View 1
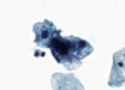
Papanicolaou-stained cervical cytology.
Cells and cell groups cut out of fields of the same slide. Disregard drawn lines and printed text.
Finding: low-grade squamous intraepithelial lesion (LSIL)
Category: epithelial cell abnormality, squamous
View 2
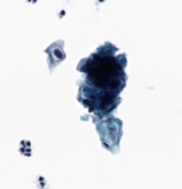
Finding: low-grade squamous intraepithelial lesion (LSIL)
Category: epithelial cell abnormality, squamous
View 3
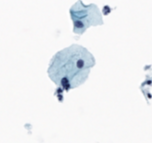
Finding: intermediate squamous cell(s)
Category: normal cellular component
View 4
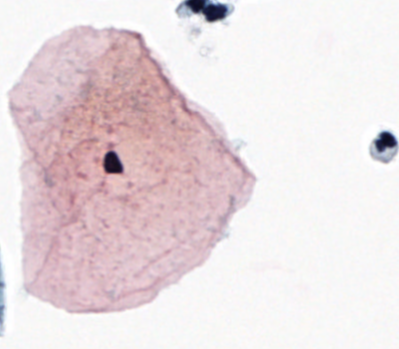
Finding: superficial squamous cell(s)
Category: normal cellular component
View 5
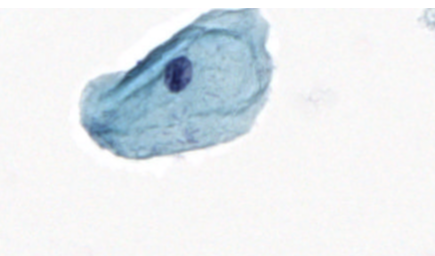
Finding: intermediate squamous cell(s)
Category: normal cellular component
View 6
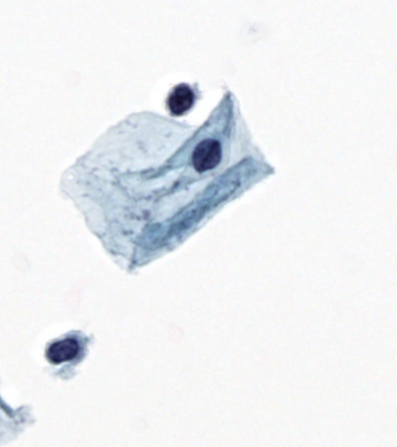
Finding: intermediate squamous cell(s)
Category: normal cellular component
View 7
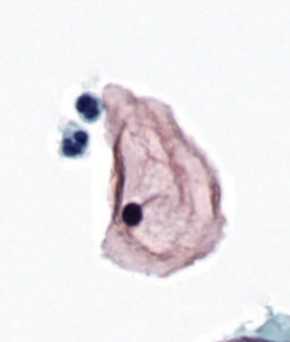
Finding: superficial squamous cell(s)
Category: normal cellular component
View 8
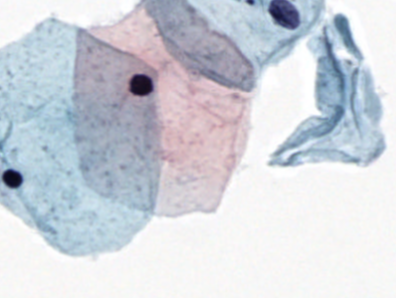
Finding: superficial squamous cell(s)
Category: normal cellular component